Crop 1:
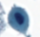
Pap test, light microscopy.
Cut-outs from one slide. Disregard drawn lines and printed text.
Seen here: parabasal cell(s) (category: normal cellular component).
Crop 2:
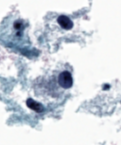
Read as atypical glandular cells, NOS.
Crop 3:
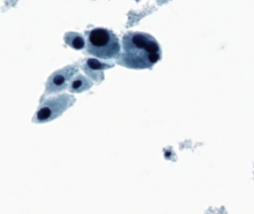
Endocervical glandular cell(s).
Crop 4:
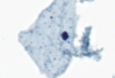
Read as superficial squamous cell(s).
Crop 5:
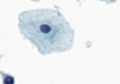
This shows intermediate squamous cell(s).
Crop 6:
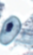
Interpretation: parabasal cell(s).